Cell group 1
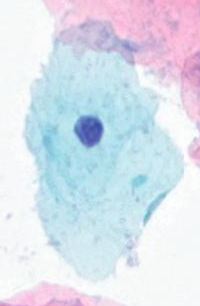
Cervical cytology, Papanicolaou stain.
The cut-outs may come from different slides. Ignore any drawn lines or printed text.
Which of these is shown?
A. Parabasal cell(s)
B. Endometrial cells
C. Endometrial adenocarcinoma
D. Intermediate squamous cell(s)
D. Intermediate squamous cell(s)
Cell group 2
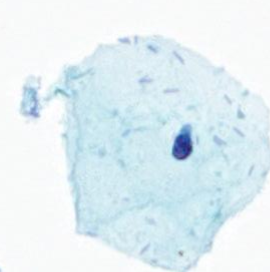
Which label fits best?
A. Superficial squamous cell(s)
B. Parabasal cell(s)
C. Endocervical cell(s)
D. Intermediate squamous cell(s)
A. Superficial squamous cell(s)